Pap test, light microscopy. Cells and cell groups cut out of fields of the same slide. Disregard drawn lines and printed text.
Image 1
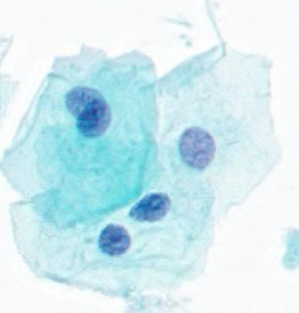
{"finding": "intermediate squamous cell(s)", "category": "normal cellular component"}
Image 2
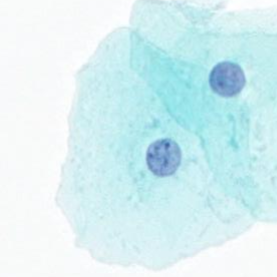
{"finding": "intermediate squamous cell(s)", "category": "normal cellular component"}